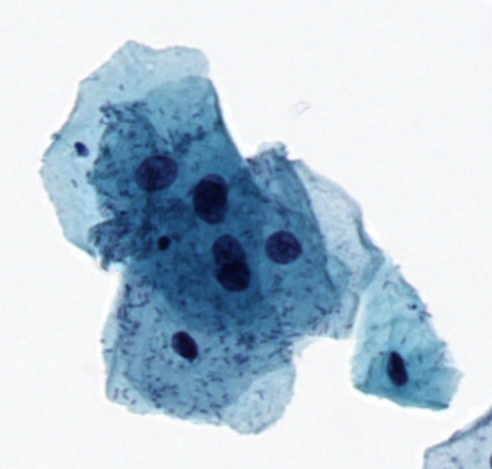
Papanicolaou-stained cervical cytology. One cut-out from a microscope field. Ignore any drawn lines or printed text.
This shows intermediate squamous cell(s).